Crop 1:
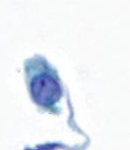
Cervical cytology, Papanicolaou stain.
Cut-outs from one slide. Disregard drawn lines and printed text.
{"finding": "histiocyte(s)"}
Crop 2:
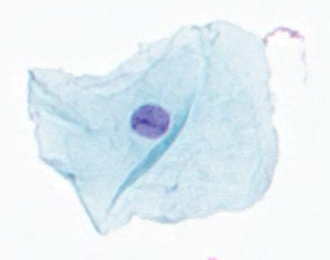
{"finding": "intermediate squamous cell(s)", "category": "normal cellular component"}
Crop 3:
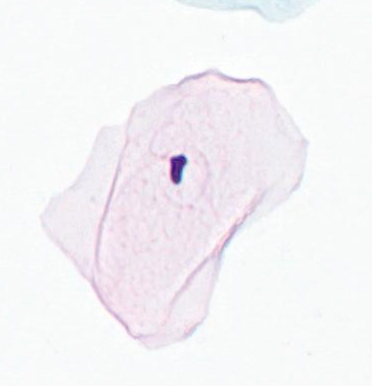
{"finding": "superficial squamous cell(s)", "category": "normal cellular component"}